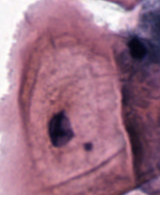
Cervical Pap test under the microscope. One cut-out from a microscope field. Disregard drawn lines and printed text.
Finding: superficial squamous cell(s)
Category: normal cellular component